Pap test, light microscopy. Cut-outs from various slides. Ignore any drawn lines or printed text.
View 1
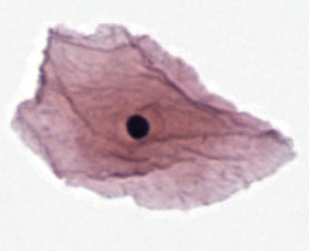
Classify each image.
Read as superficial squamous cell(s).
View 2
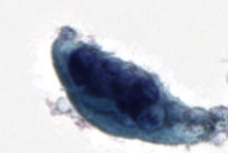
The finding here is atypical glandular cells, NOS.
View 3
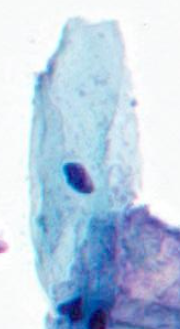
Read as superficial squamous cell(s).
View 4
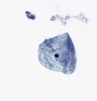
Gardnerella vaginalis (shift in flora suggestive of bacterial vaginosis).
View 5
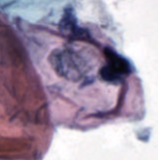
ASC-US.